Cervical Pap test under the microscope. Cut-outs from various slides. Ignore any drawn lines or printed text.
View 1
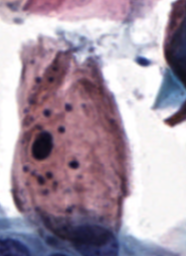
Read as superficial squamous cell(s).
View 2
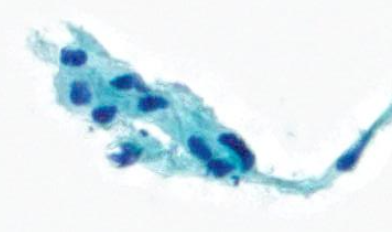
Squamous metaplasia. Category: non-neoplastic finding.
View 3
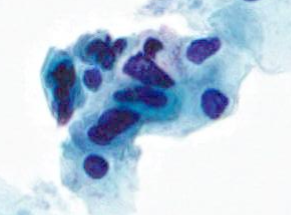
Seen here: HSIL (category: epithelial cell abnormality, squamous).
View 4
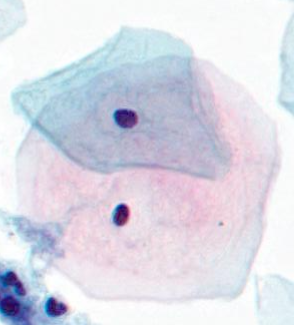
Interpretation: superficial squamous cell(s).
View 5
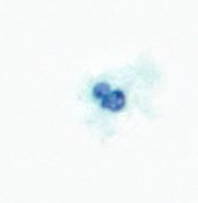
Interpretation: neutrophil(s).
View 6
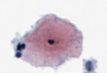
Interpretation: superficial squamous cell(s).